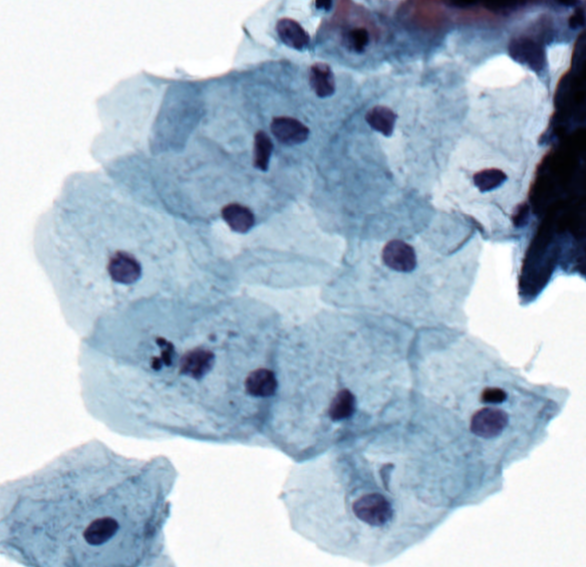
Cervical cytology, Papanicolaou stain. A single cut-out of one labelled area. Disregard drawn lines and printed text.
{"finding": "intermediate squamous cell(s)", "category": "normal cellular component"}